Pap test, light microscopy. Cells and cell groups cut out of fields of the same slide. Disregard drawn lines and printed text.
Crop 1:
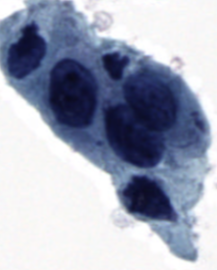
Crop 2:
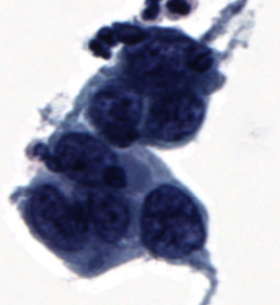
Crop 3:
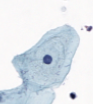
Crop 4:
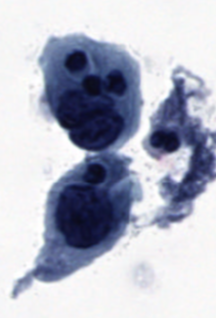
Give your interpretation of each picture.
Crop 1: high-grade squamous intraepithelial lesion (HSIL)
Crop 2: high-grade squamous intraepithelial lesion (HSIL)
Crop 3: intermediate squamous cell(s)
Crop 4: high-grade squamous intraepithelial lesion (HSIL)